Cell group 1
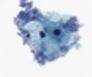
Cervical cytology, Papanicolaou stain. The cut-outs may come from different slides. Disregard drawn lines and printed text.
The finding here is Gardnerella vaginalis (shift in flora suggestive of bacterial vaginosis).
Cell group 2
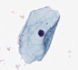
Seen here: intermediate squamous cell(s) (category: normal cellular component).
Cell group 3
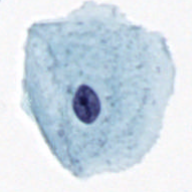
Interpretation: intermediate squamous cell(s).